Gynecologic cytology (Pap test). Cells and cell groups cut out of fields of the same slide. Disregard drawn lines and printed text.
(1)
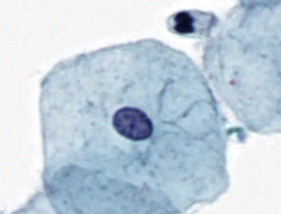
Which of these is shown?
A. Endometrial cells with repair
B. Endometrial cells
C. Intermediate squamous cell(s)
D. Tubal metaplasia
C. Intermediate squamous cell(s)
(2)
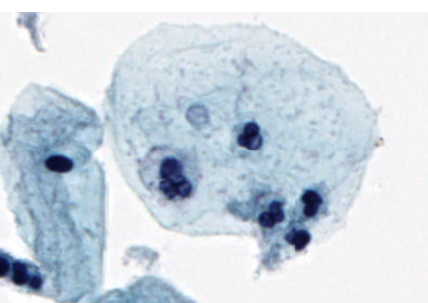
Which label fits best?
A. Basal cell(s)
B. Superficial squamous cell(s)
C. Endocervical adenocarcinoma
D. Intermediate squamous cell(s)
B. Superficial squamous cell(s)
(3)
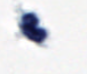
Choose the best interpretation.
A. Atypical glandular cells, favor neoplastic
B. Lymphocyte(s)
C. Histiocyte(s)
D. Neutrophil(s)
D. Neutrophil(s)